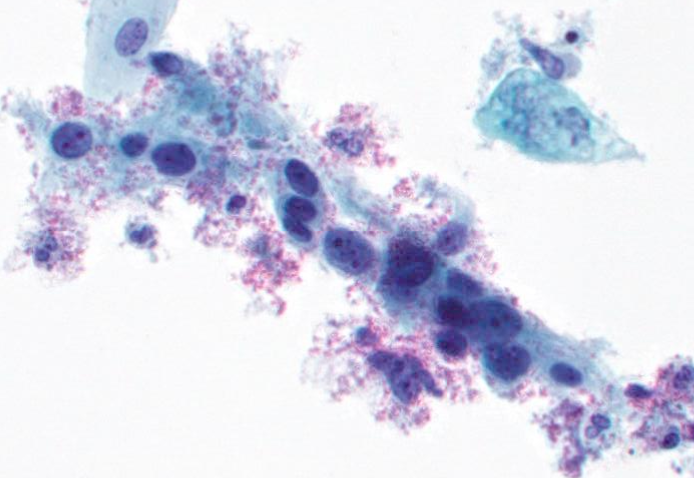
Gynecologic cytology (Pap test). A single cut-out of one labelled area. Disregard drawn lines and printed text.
{"finding": "ASC-H", "category": "epithelial cell abnormality, squamous"}